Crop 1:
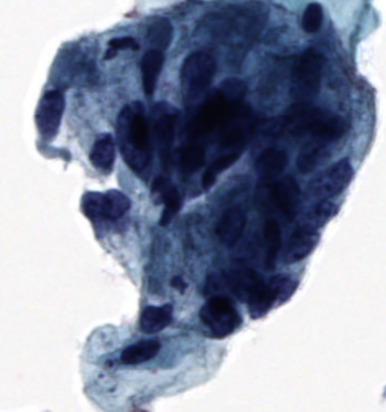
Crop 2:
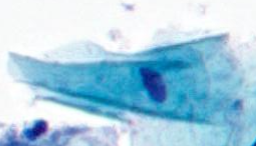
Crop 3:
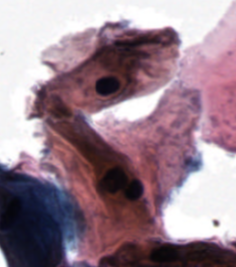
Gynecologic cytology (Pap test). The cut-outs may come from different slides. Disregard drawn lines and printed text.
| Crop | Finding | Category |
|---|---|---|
| 1 | endocervical cell(s) | normal cellular component |
| 2 | intermediate squamous cell(s) | normal cellular component |
| 3 | superficial squamous cell(s) | normal cellular component |